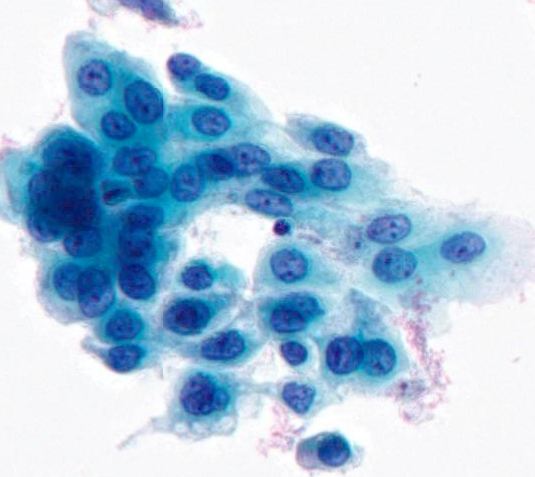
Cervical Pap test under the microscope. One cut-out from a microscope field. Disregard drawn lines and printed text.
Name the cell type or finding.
High-grade squamous intraepithelial lesion (HSIL). Category: epithelial cell abnormality, squamous.